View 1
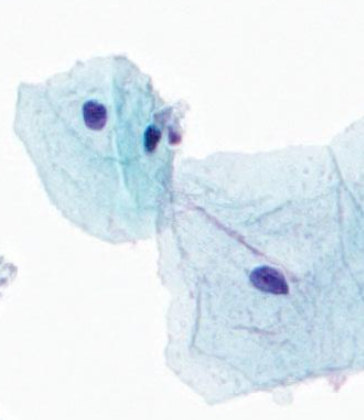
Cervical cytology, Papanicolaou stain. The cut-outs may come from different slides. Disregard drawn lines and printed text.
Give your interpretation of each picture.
Interpretation: intermediate squamous cell(s).
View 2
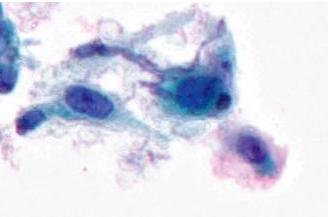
This shows HSIL.
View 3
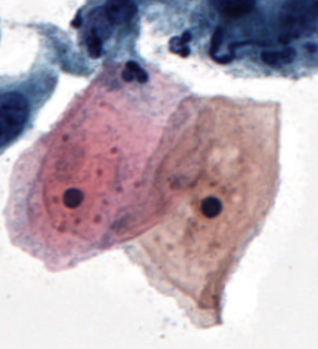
Superficial squamous cell(s). Category: normal cellular component.